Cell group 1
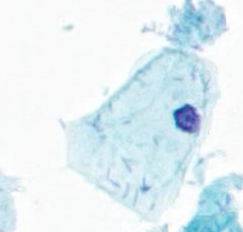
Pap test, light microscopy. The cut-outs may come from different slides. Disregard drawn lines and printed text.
Seen here: superficial squamous cell(s) (category: normal cellular component).
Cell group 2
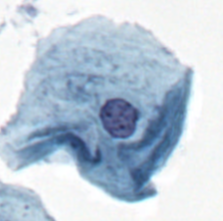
Read as intermediate squamous cell(s).
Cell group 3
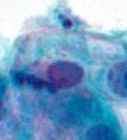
LSIL.
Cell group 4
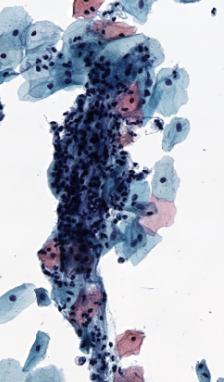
Neutrophil(s).
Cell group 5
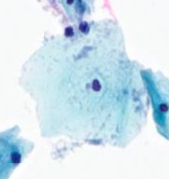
This shows superficial squamous cell(s).